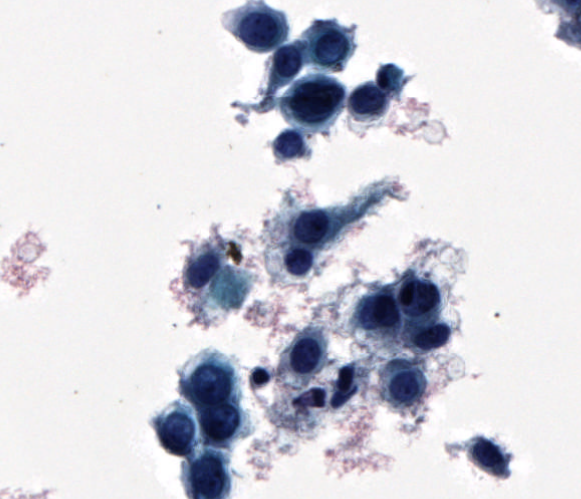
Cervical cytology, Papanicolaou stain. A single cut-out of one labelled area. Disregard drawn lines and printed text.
Atypical squamous cells, cannot exclude HSIL (ASC-H). Category: epithelial cell abnormality, squamous.